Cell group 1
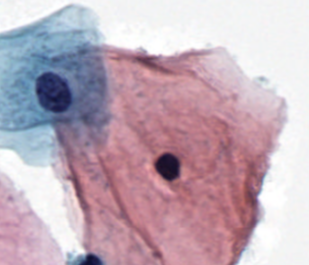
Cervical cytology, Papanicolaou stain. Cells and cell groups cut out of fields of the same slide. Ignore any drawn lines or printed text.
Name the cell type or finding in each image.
Superficial squamous cell(s). Category: normal cellular component.
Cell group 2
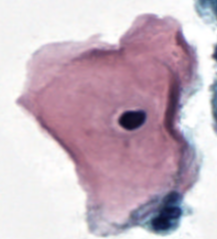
Interpretation: superficial squamous cell(s).
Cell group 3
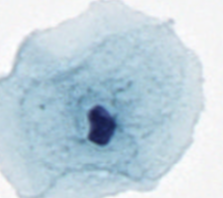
The finding here is intermediate squamous cell(s).
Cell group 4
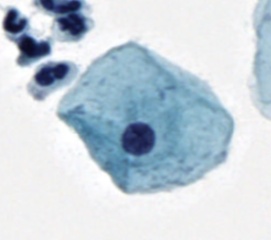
Interpretation: intermediate squamous cell(s).
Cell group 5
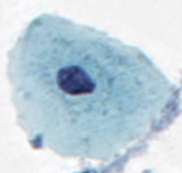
Intermediate squamous cell(s).
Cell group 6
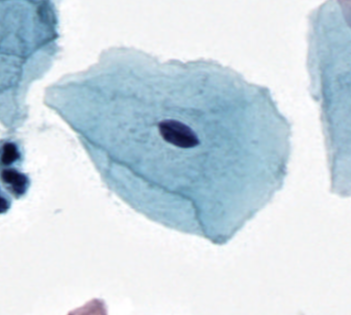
Intermediate squamous cell(s).